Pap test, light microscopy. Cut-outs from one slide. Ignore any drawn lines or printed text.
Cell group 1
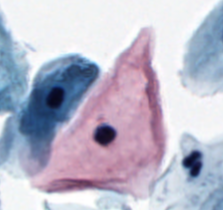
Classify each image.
Seen here: superficial squamous cell(s) (category: normal cellular component).
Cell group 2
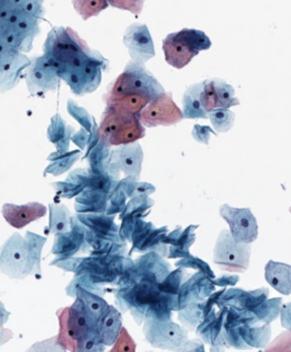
The finding here is Candida spp.
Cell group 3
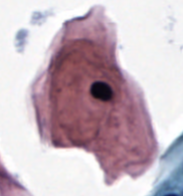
Seen here: superficial squamous cell(s) (category: normal cellular component).